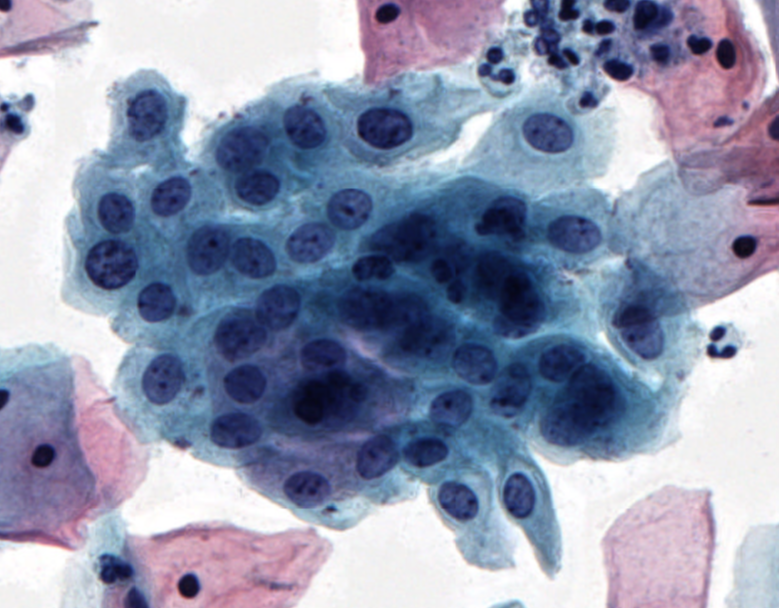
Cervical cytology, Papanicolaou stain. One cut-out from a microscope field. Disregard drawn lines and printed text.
Interpretation: squamous metaplasia.